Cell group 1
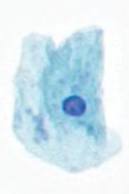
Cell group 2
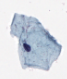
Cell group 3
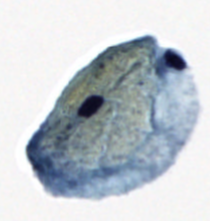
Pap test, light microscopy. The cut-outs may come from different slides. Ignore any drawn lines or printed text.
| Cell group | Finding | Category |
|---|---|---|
| 1 | intermediate squamous cell(s) | normal cellular component |
| 2 | intermediate squamous cell(s) | normal cellular component |
| 3 | superficial squamous cell(s) | normal cellular component |